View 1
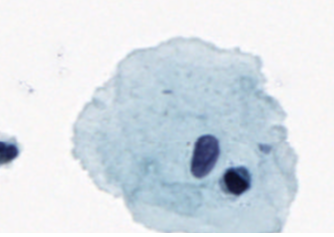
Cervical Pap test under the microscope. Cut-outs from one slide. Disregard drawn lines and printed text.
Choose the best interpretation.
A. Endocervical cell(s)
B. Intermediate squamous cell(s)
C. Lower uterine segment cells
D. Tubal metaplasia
B. Intermediate squamous cell(s)
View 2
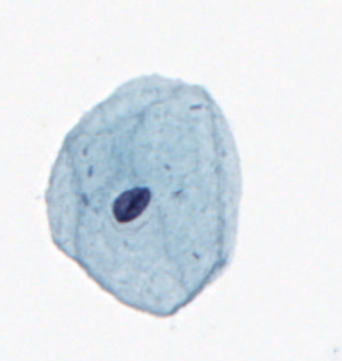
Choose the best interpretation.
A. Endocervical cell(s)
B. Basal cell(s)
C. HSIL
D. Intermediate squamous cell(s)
D. Intermediate squamous cell(s)
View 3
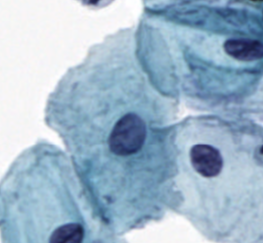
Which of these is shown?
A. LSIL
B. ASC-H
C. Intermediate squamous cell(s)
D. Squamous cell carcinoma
C. Intermediate squamous cell(s)